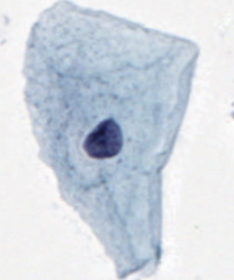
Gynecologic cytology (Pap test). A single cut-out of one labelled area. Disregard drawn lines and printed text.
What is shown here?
Intermediate squamous cell(s). Category: normal cellular component.